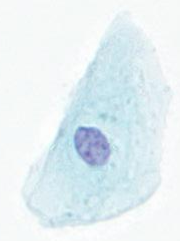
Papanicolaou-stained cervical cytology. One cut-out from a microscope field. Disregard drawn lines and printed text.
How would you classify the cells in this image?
Seen here: intermediate squamous cell(s) (category: normal cellular component).